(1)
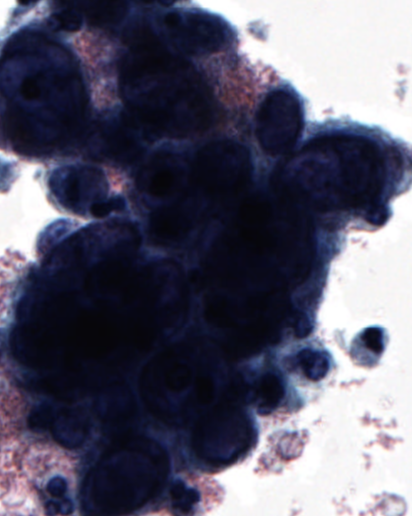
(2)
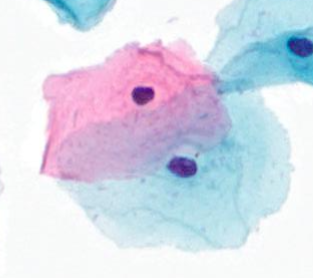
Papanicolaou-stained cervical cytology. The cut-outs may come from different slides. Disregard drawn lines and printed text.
Image 1: cell(s) infected with herpes simplex virus (HSV)
Image 2: superficial squamous cell(s)